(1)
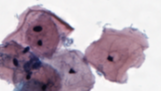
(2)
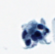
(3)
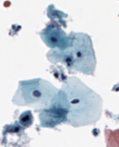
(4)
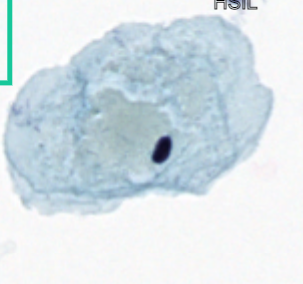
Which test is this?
Pap test, light microscopy.
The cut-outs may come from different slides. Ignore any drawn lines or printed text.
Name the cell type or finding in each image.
Image 1: superficial squamous cell(s)
Image 2: neutrophil(s)
Image 3: intermediate squamous cell(s)
Image 4: superficial squamous cell(s)